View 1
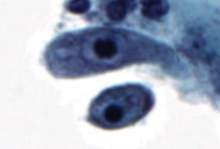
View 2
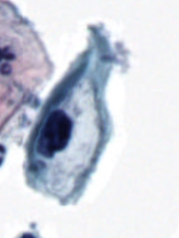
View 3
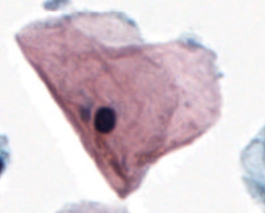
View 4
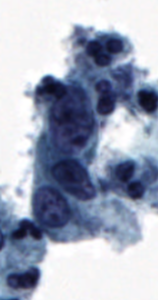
Cervical Pap test under the microscope.
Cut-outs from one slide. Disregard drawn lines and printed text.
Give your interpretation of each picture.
View 1: squamous metaplasia
View 2: atypical squamous cells of undetermined significance (ASC-US)
View 3: superficial squamous cell(s)
View 4: endocervical glandular cell(s)